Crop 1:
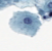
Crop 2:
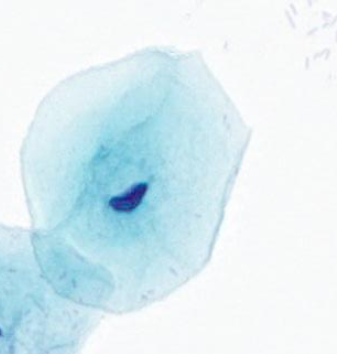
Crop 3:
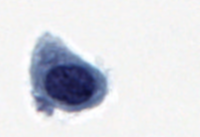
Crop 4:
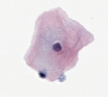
Cervical cytology, Papanicolaou stain.
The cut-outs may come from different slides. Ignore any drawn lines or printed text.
Crop 1: squamous metaplasia
Crop 2: superficial squamous cell(s)
Crop 3: squamous metaplasia
Crop 4: superficial squamous cell(s)